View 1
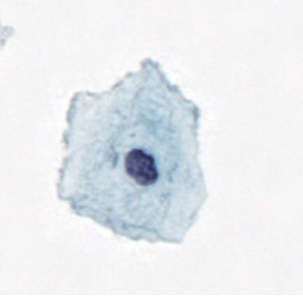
Gynecologic cytology (Pap test).
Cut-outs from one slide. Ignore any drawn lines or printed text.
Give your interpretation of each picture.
Intermediate squamous cell(s). Category: normal cellular component.
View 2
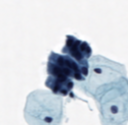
Endocervical glandular cell(s). Category: normal cellular component.
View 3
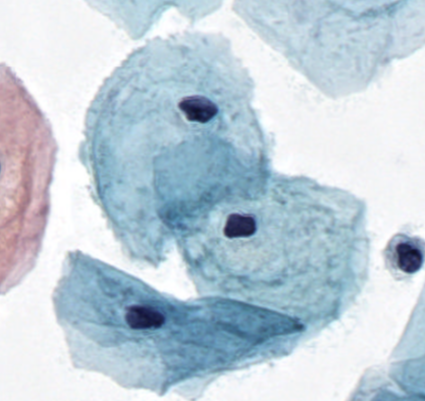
The finding here is intermediate squamous cell(s).
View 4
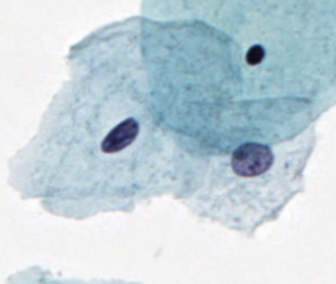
The finding here is intermediate squamous cell(s).